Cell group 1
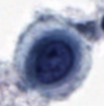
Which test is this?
Pap test, light microscopy.
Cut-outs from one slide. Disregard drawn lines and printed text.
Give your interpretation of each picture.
The finding here is parabasal cell(s).
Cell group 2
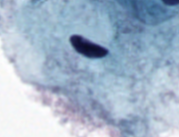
Interpretation: superficial squamous cell(s).
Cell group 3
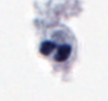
Neutrophil(s).
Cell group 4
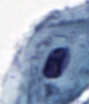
Read as intermediate squamous cell(s).
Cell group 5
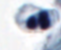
Interpretation: neutrophil(s).
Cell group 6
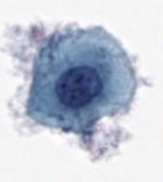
Seen here: parabasal cell(s) (category: normal cellular component).
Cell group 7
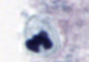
Neutrophil(s).
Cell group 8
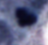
Interpretation: neutrophil(s).